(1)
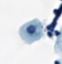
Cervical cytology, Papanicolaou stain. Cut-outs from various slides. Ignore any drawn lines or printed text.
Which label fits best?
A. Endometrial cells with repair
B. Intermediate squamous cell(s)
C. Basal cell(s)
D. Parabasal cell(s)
D. Parabasal cell(s)
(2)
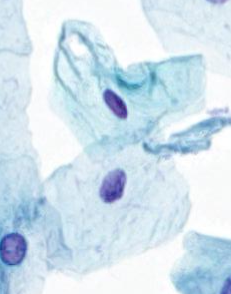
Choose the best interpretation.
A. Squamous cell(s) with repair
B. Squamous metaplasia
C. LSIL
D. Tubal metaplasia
C. LSIL
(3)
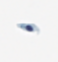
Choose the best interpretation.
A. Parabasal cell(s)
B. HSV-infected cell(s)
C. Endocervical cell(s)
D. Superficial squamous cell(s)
C. Endocervical cell(s)